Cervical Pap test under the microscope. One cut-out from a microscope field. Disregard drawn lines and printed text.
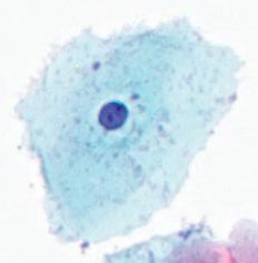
This shows Gardnerella vaginalis.